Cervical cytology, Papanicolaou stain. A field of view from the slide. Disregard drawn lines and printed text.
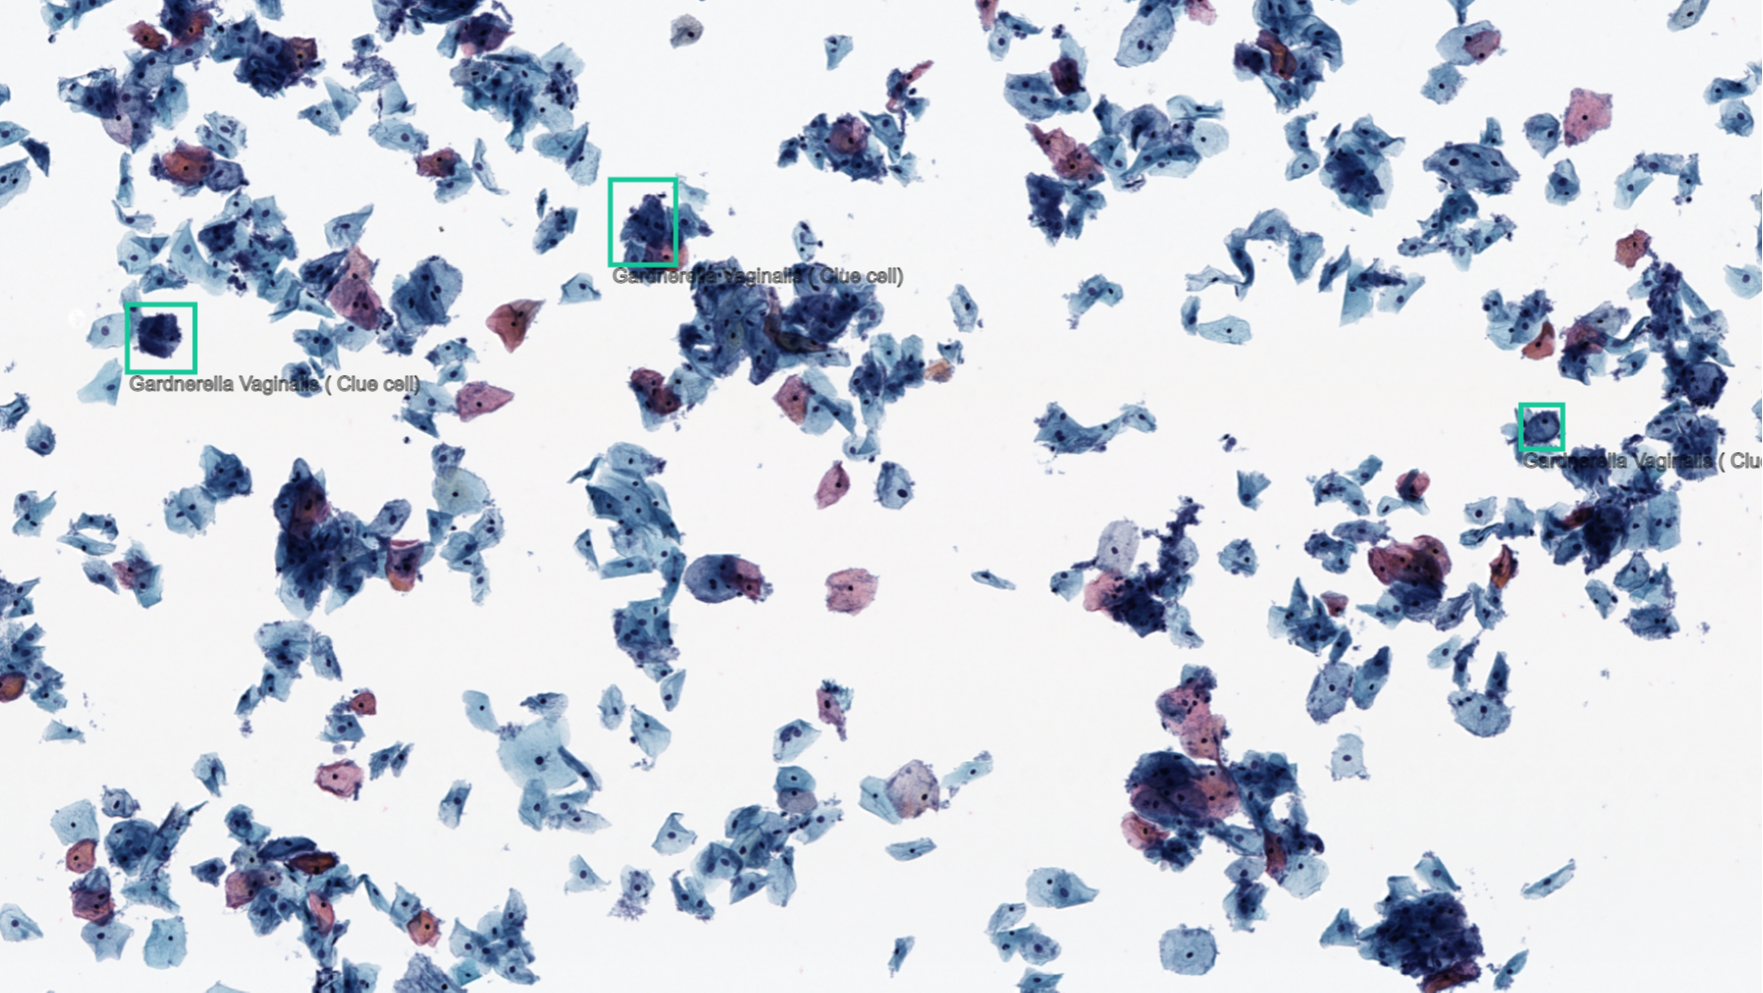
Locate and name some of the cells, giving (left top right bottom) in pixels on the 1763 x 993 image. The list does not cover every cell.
1. Gardnerella vaginalis (shift in flora suggestive of bacterial vaginosis): (128 305 196 373)
2. Gardnerella vaginalis (shift in flora suggestive of bacterial vaginosis): (611 180 676 265)
3. Gardnerella vaginalis (shift in flora suggestive of bacterial vaginosis): (1521 405 1563 450)
4. Gardnerella vaginalis (shift in flora suggestive of bacterial vaginosis): (1672 354 1732 424)